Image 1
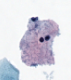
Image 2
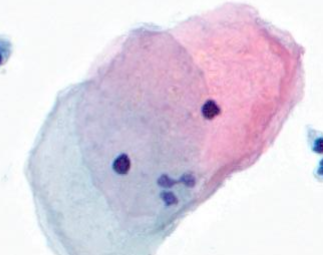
Cervical cytology, Papanicolaou stain.
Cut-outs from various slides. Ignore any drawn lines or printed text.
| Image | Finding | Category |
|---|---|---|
| 1 | superficial squamous cell(s) | normal cellular component |
| 2 | superficial squamous cell(s) | normal cellular component |